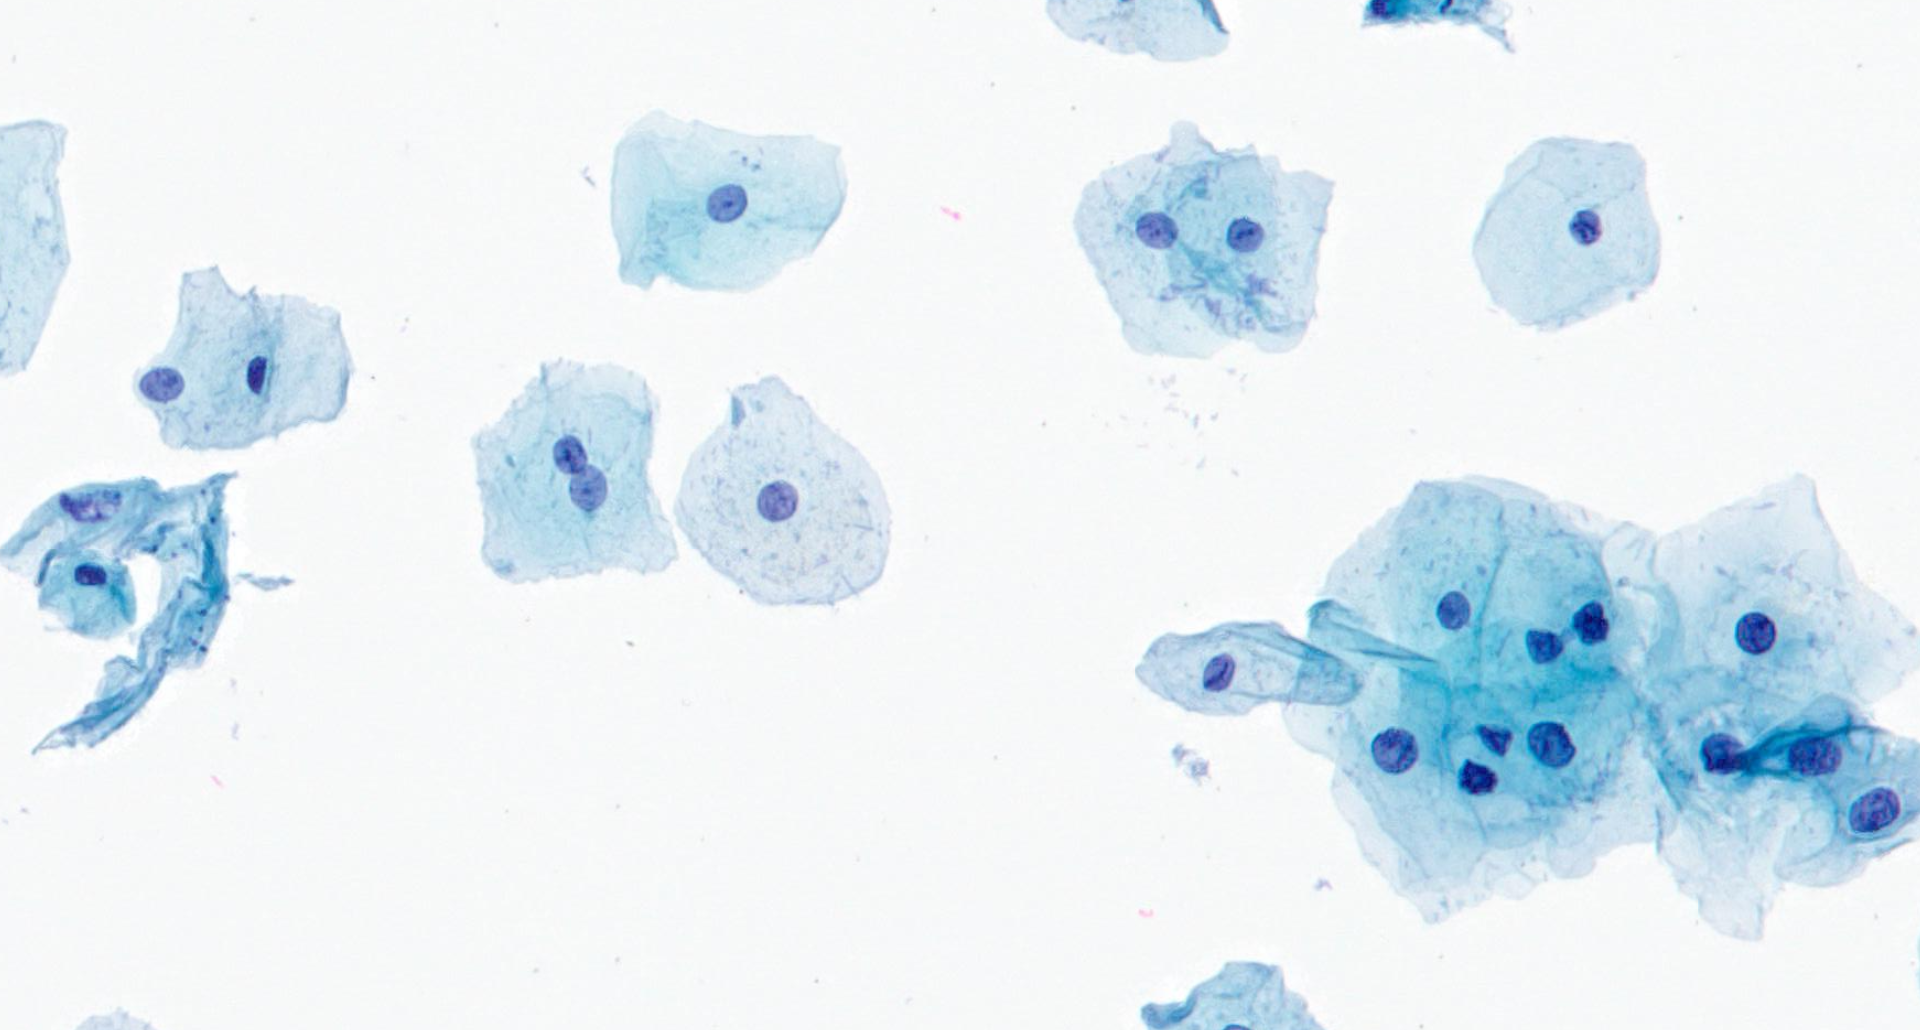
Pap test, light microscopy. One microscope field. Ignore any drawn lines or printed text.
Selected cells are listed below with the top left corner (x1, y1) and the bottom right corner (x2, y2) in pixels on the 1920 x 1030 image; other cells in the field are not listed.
1. Intermediate squamous cell(s): x1=124, y1=261, x2=390, y2=469
2. Intermediate squamous cell(s): x1=458, y1=356, x2=692, y2=586
3. Intermediate squamous cell(s): x1=582, y1=99, x2=853, y2=306
4. Intermediate squamous cell(s): x1=679, y1=356, x2=907, y2=622
5. Intermediate squamous cell(s): x1=1051, y1=106, x2=1345, y2=372
6. Intermediate squamous cell(s): x1=1128, y1=448, x2=1920, y2=945
7. Intermediate squamous cell(s): x1=1442, y1=115, x2=1696, y2=358